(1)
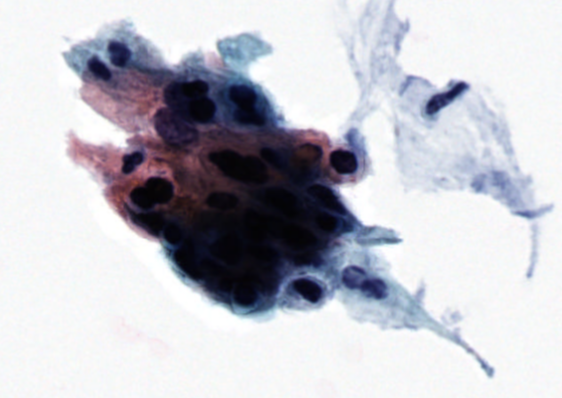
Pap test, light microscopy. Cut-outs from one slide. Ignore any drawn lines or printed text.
Finding: ASC-H
Category: epithelial cell abnormality, squamous
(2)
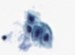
Finding: ASC-H
Category: epithelial cell abnormality, squamous
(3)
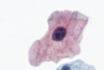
Finding: low-grade squamous intraepithelial lesion (LSIL)
Category: epithelial cell abnormality, squamous
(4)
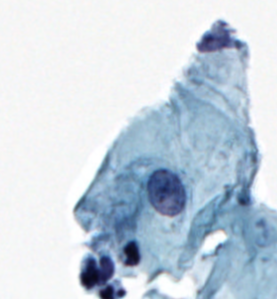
Finding: intermediate squamous cell(s)
Category: normal cellular component
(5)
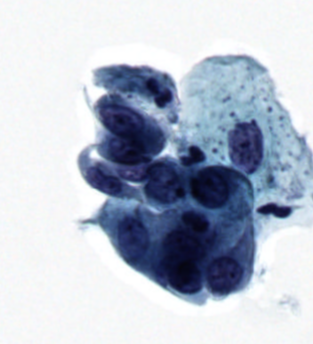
Finding: ASC-H
Category: epithelial cell abnormality, squamous